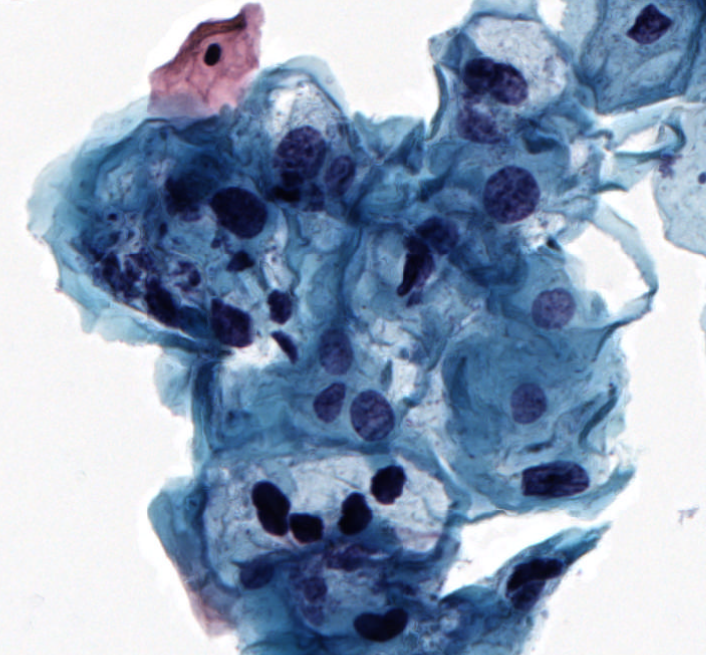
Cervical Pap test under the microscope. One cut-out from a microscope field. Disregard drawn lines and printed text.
Interpretation: LSIL.